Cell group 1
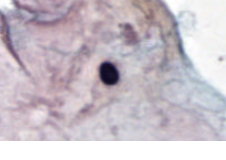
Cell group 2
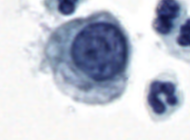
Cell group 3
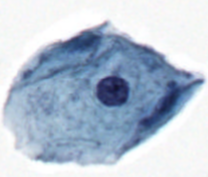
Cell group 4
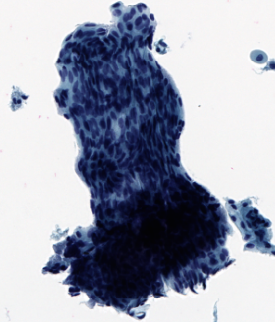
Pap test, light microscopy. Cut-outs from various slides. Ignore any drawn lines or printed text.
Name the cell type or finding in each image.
Cell group 1: superficial squamous cell(s)
Cell group 2: atypical squamous cells, cannot exclude HSIL (ASC-H)
Cell group 3: intermediate squamous cell(s)
Cell group 4: parabasal cell(s)